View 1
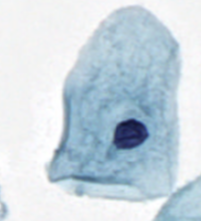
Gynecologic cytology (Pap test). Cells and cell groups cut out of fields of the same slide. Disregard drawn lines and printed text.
Finding: intermediate squamous cell(s)
Category: normal cellular component
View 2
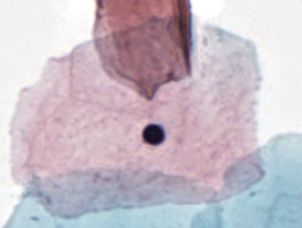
Finding: superficial squamous cell(s)
Category: normal cellular component
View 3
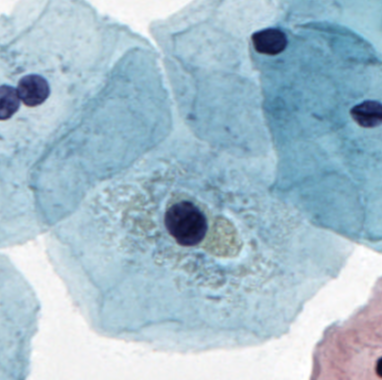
Finding: intermediate squamous cell(s)
Category: normal cellular component
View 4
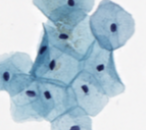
Finding: intermediate squamous cell(s)
Category: normal cellular component